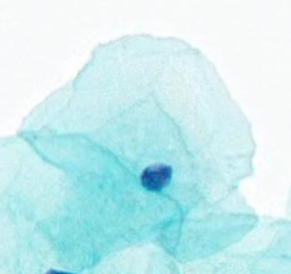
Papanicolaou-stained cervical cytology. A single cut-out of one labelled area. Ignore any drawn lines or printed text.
{"finding": "intermediate squamous cell(s)", "category": "normal cellular component"}